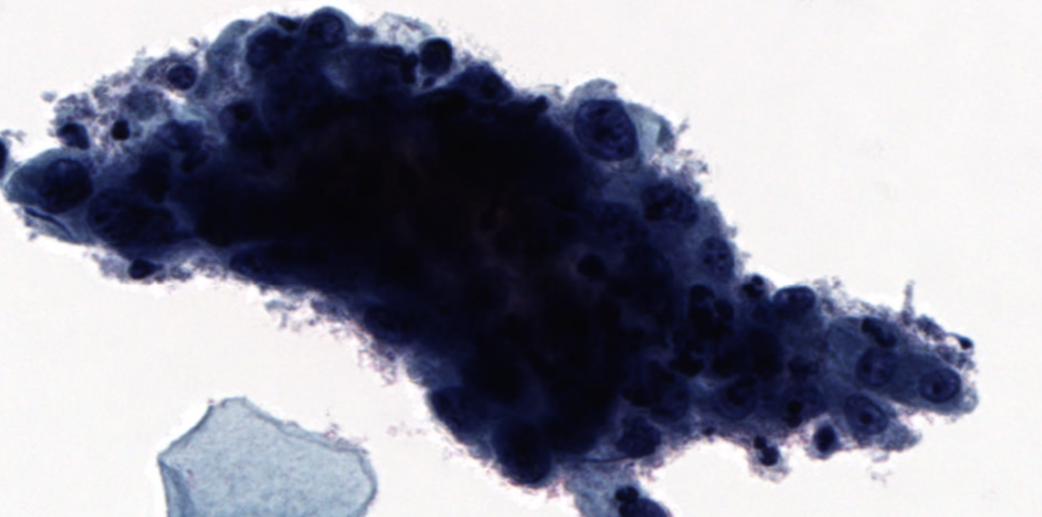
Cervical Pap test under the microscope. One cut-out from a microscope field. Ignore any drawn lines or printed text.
{"finding": "HSIL", "category": "epithelial cell abnormality, squamous"}